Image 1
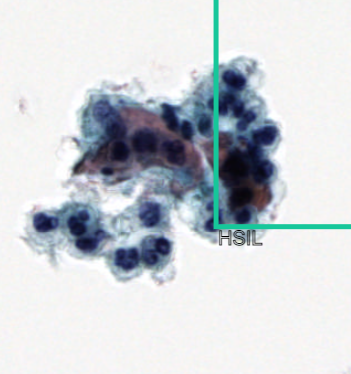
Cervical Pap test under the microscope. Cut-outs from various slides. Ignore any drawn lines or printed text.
The finding here is neutrophil(s).
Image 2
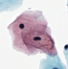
The finding here is superficial squamous cell(s).
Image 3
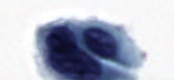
Keratotic change.
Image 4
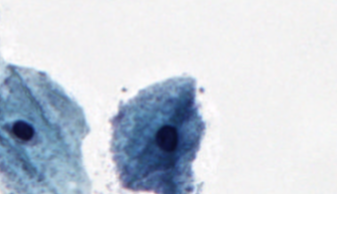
Interpretation: intermediate squamous cell(s).
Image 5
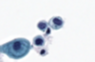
HSIL. Category: epithelial cell abnormality, squamous.
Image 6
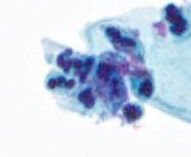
The finding here is neutrophil(s).